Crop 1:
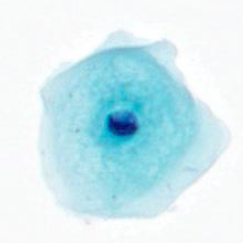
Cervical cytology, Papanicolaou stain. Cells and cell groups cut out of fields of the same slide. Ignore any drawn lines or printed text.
Interpretation: superficial squamous cell(s).
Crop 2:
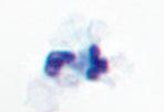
The finding here is neutrophil(s).
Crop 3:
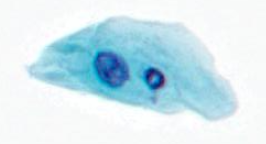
Seen here: intermediate squamous cell(s) (category: normal cellular component).
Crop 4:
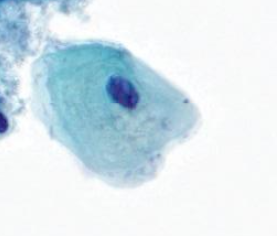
This shows intermediate squamous cell(s).